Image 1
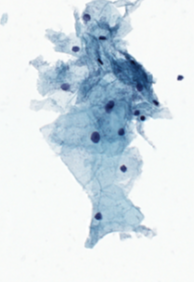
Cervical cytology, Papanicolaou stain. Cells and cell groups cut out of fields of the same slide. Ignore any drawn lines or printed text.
Superficial squamous cell(s).
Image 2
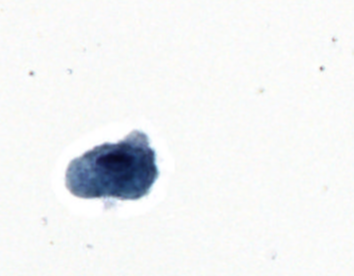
Parabasal cell(s). Category: normal cellular component.
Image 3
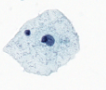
The finding here is Gardnerella vaginalis.
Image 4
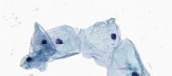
Superficial squamous cell(s).